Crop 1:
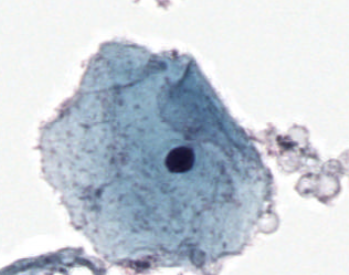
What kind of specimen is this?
Pap test, light microscopy.
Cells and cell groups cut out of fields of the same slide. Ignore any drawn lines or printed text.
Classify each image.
The finding here is intermediate squamous cell(s).
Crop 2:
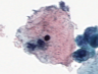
Superficial squamous cell(s). Category: normal cellular component.
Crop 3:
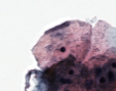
Read as superficial squamous cell(s).
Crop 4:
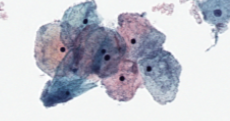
The finding here is superficial squamous cell(s).
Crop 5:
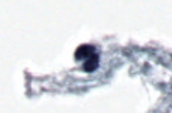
This shows neutrophil(s).
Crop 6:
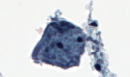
Gardnerella vaginalis. Category: organism.
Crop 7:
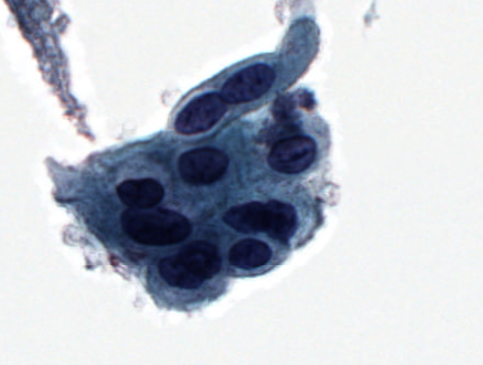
This shows high-grade squamous intraepithelial lesion (HSIL).
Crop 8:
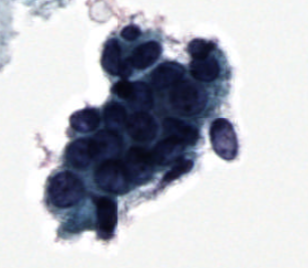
Seen here: high-grade squamous intraepithelial lesion (HSIL) (category: epithelial cell abnormality, squamous).